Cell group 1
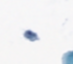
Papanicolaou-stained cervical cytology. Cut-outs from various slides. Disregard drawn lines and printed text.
{"finding": "Trichomonas vaginalis", "category": "organism"}
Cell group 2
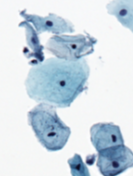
{"finding": "intermediate squamous cell(s)", "category": "normal cellular component"}
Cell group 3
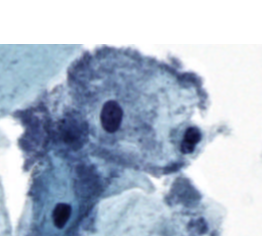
{"finding": "Gardnerella vaginalis", "category": "organism"}
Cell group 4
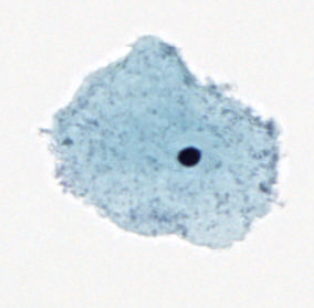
{"finding": "Gardnerella vaginalis", "category": "organism"}
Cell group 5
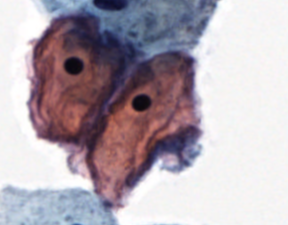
{"finding": "superficial squamous cell(s)", "category": "normal cellular component"}
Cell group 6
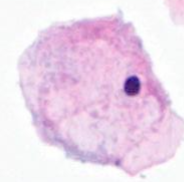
{"finding": "superficial squamous cell(s)", "category": "normal cellular component"}
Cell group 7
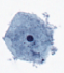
{"finding": "Gardnerella vaginalis", "category": "organism"}
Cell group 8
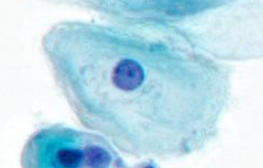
{"finding": "intermediate squamous cell(s)", "category": "normal cellular component"}